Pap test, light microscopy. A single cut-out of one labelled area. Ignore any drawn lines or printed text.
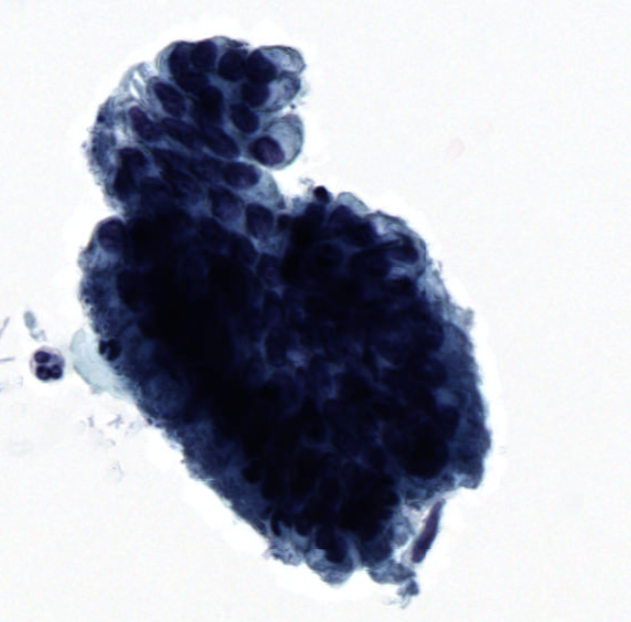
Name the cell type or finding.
Interpretation: squamous cell(s) with repair.